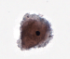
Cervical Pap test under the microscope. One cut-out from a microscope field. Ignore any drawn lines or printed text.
Read as superficial squamous cell(s).